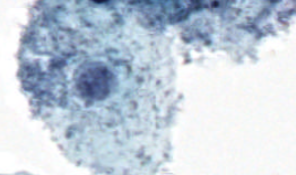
Cervical cytology, Papanicolaou stain.
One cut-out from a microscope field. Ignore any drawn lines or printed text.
Seen here: Gardnerella vaginalis (category: organism).